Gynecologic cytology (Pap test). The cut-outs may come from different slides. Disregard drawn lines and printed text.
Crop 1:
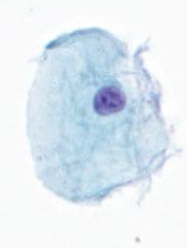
Seen here: intermediate squamous cell(s) (category: normal cellular component).
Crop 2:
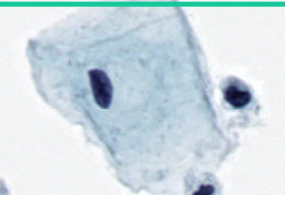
Intermediate squamous cell(s).
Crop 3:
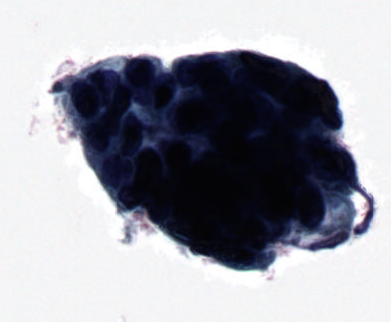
Read as endometrial cells.
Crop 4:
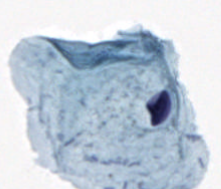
Seen here: superficial squamous cell(s) (category: normal cellular component).